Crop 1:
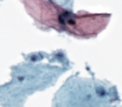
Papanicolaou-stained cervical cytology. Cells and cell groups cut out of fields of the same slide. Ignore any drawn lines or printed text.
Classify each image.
Trichomonas vaginalis. Category: organism.
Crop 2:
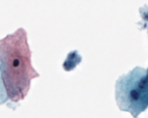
Seen here: Trichomonas vaginalis (category: organism).
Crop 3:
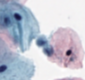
Seen here: Trichomonas vaginalis (category: organism).